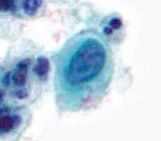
Papanicolaou-stained cervical cytology.
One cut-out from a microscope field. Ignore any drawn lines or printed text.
This shows HSIL.